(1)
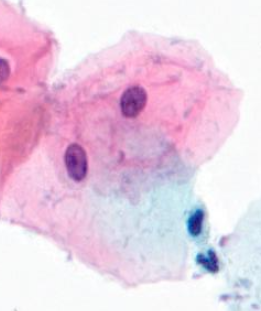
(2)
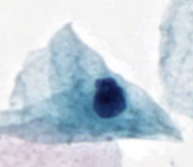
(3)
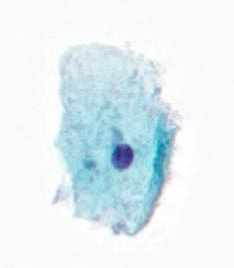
Pap test, light microscopy.
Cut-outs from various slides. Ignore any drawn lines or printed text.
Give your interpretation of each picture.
Image 1: superficial squamous cell(s)
Image 2: squamous metaplasia
Image 3: intermediate squamous cell(s)